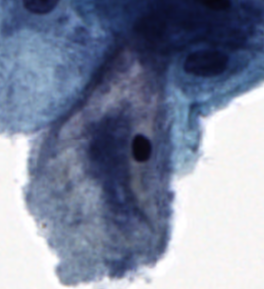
Pap test, light microscopy.
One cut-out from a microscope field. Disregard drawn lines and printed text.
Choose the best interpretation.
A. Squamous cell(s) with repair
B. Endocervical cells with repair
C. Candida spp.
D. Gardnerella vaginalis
D. Gardnerella vaginalis